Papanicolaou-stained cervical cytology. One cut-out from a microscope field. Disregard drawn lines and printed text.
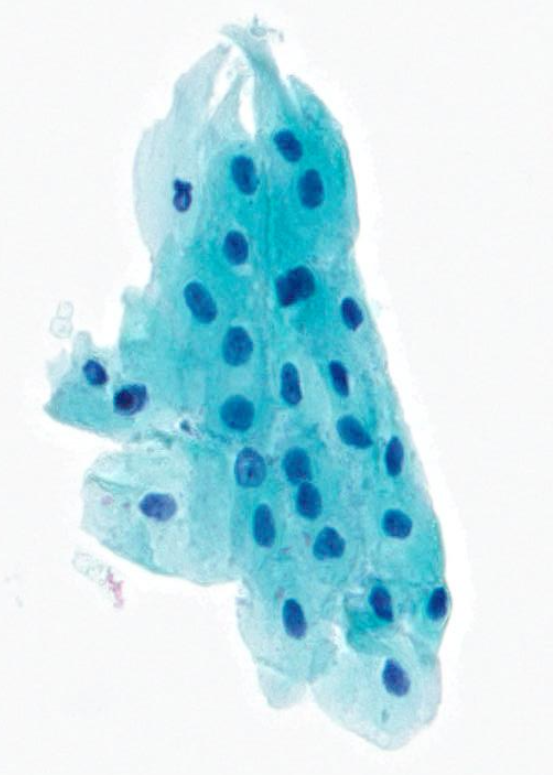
Squamous metaplasia. Category: non-neoplastic finding.